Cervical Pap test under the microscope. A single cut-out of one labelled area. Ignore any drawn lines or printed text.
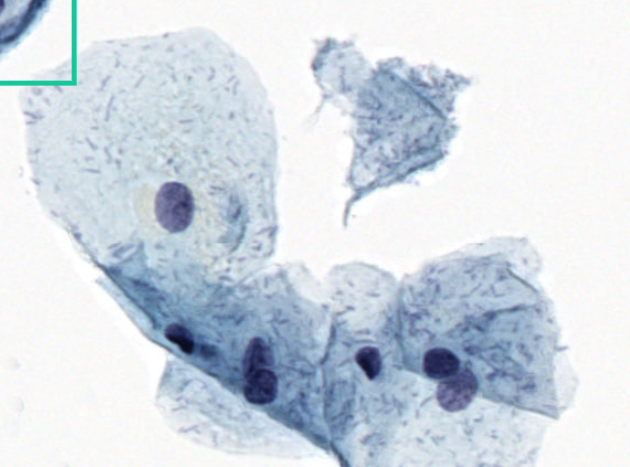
Seen here: intermediate squamous cell(s) (category: normal cellular component).